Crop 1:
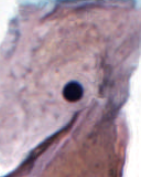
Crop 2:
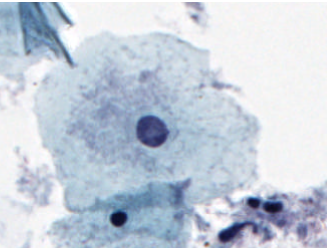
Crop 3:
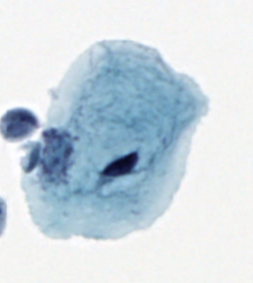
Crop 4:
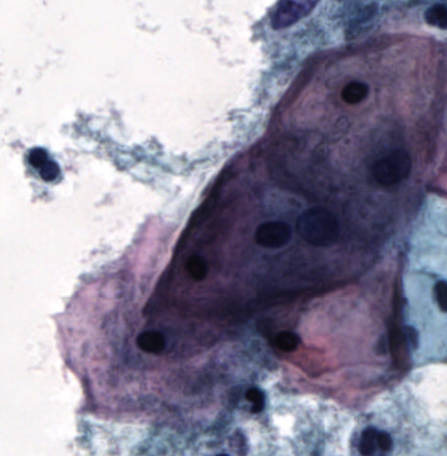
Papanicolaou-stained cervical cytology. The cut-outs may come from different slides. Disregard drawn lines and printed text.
Crop 1: superficial squamous cell(s)
Crop 2: intermediate squamous cell(s)
Crop 3: intermediate squamous cell(s)
Crop 4: superficial squamous cell(s)